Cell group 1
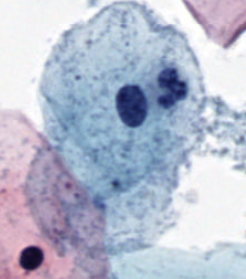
Gynecologic cytology (Pap test).
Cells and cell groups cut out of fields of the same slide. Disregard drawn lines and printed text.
Interpretation: intermediate squamous cell(s).
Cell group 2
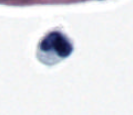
Neutrophil(s).
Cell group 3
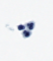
Neutrophil(s).
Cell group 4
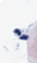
Read as neutrophil(s).
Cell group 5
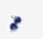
The finding here is neutrophil(s).
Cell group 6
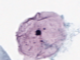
This shows superficial squamous cell(s).